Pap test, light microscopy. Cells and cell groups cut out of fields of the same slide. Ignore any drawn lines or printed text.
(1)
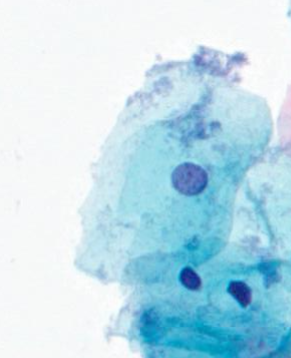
The finding here is intermediate squamous cell(s).
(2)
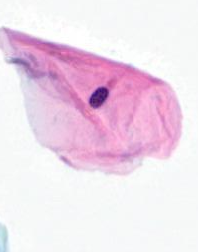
Superficial squamous cell(s).